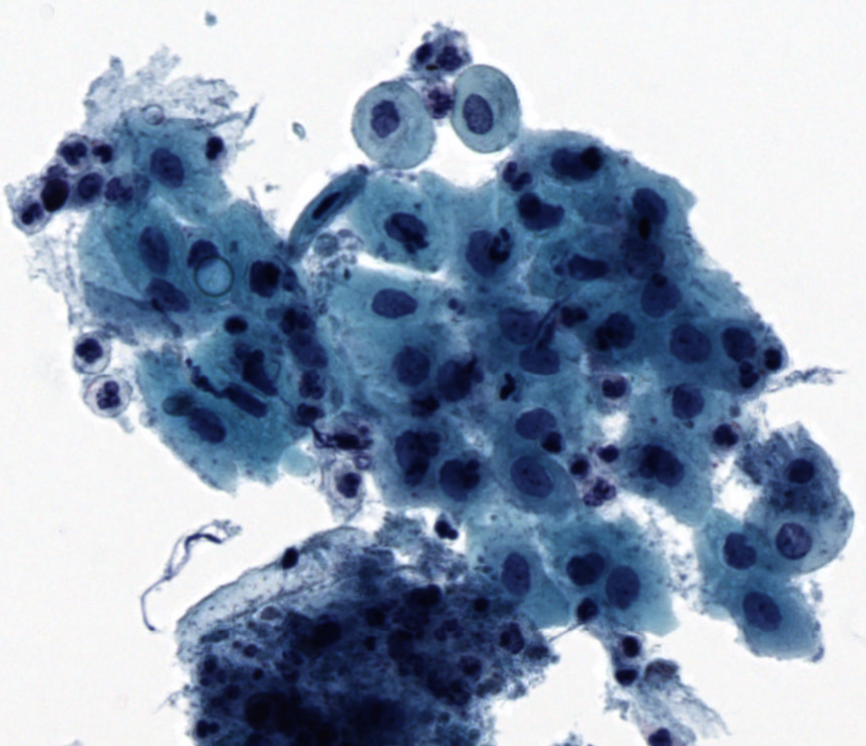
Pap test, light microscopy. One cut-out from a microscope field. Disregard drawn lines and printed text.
Squamous metaplasia. Category: non-neoplastic finding.